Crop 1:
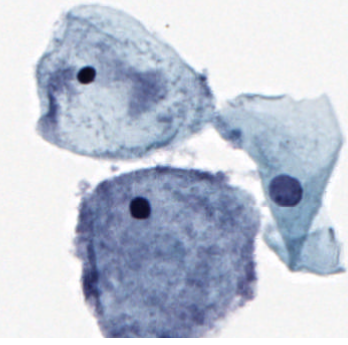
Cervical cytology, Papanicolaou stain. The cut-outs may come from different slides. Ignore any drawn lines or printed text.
Shift in flora suggestive of bacterial vaginosis.
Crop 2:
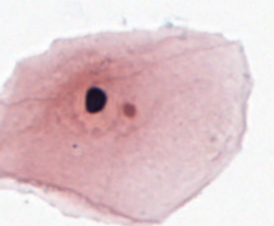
Superficial squamous cell(s). Category: normal cellular component.
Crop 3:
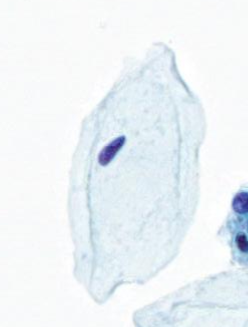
Read as superficial squamous cell(s).
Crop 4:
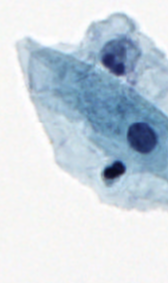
This shows intermediate squamous cell(s).
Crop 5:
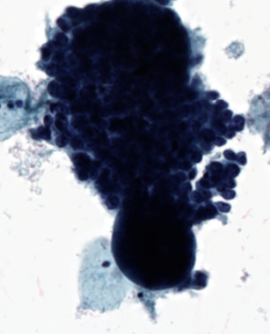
The finding here is endometrial cells.